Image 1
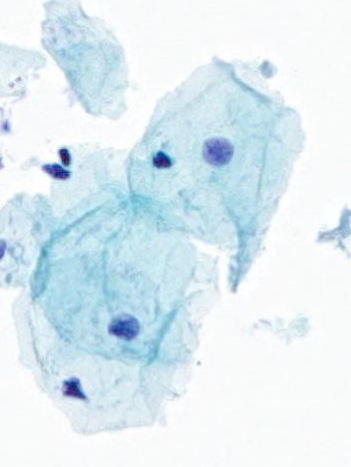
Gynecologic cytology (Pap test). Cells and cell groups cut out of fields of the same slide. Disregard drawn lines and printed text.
Interpretation: intermediate squamous cell(s).
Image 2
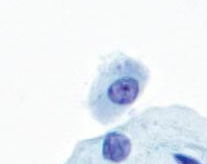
Interpretation: atypical squamous cells of undetermined significance (ASC-US).
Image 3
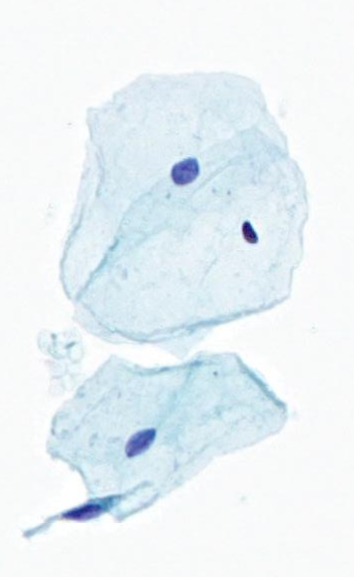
Read as intermediate squamous cell(s).
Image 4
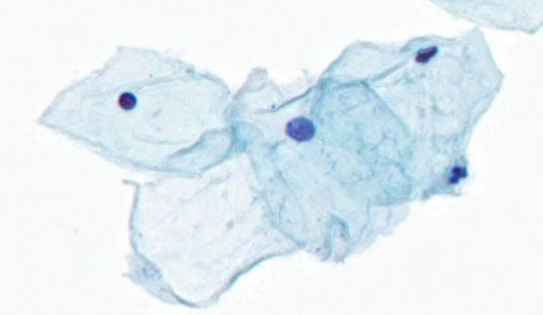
This shows intermediate squamous cell(s).
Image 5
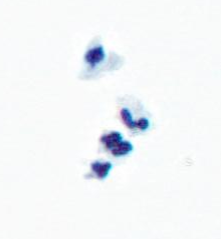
Polymorphonuclear neutrophil(s).